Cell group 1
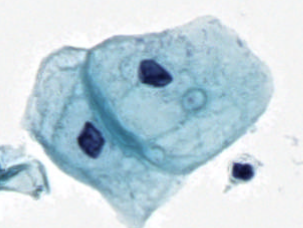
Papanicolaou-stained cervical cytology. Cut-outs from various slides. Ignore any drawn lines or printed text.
{"finding": "intermediate squamous cell(s)", "category": "normal cellular component"}
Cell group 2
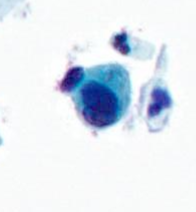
{"finding": "HSIL", "category": "epithelial cell abnormality, squamous"}
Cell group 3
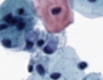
{"finding": "endocervical cell(s)", "category": "normal cellular component"}